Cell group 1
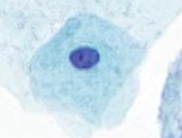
Papanicolaou-stained cervical cytology.
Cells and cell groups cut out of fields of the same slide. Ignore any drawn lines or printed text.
This shows low-grade squamous intraepithelial lesion (LSIL).
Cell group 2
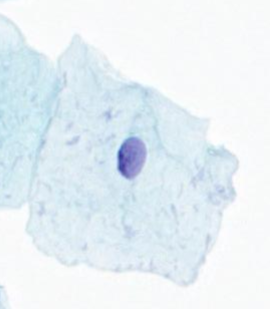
ASC-US.
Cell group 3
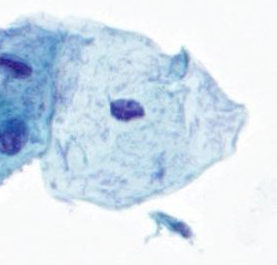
Read as ASC-US.
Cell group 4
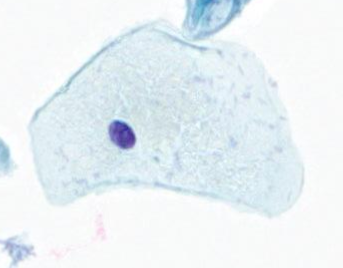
Interpretation: ASC-US.
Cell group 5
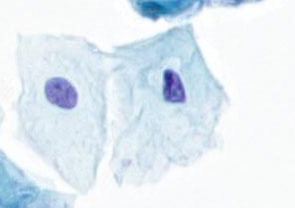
ASC-US.
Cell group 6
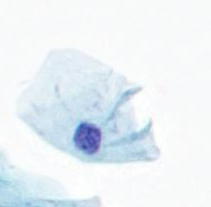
Interpretation: ASC-US.
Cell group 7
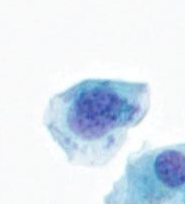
This shows low-grade squamous intraepithelial lesion (LSIL).
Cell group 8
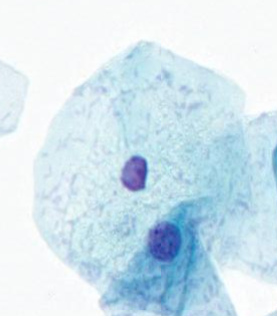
Seen here: ASC-US (category: epithelial cell abnormality, squamous).